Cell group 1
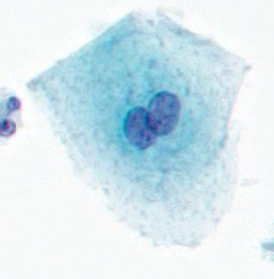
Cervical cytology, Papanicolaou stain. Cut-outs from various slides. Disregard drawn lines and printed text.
Finding: intermediate squamous cell(s)
Category: normal cellular component
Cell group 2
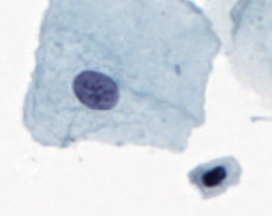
Finding: intermediate squamous cell(s)
Category: normal cellular component
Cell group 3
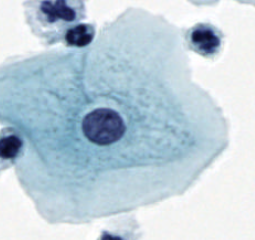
Finding: intermediate squamous cell(s)
Category: normal cellular component
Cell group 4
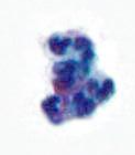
Finding: polymorphonuclear neutrophil(s)